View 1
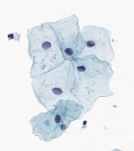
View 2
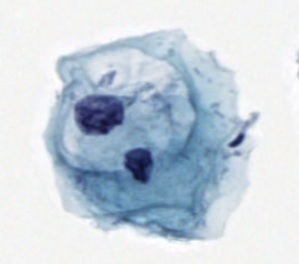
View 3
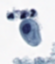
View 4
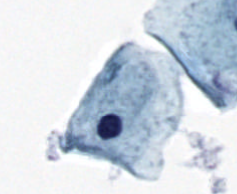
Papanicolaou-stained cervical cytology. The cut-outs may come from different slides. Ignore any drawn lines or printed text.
View 1: superficial squamous cell(s)
View 2: ASC-US
View 3: squamous metaplasia
View 4: intermediate squamous cell(s)